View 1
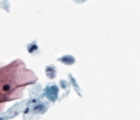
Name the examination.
Pap test, light microscopy.
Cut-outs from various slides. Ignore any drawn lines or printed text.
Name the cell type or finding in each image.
Trichomonas vaginalis. Category: organism.
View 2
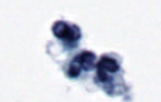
The finding here is neutrophil(s).
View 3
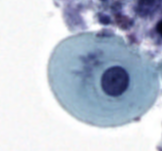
Seen here: parabasal cell(s) (category: normal cellular component).
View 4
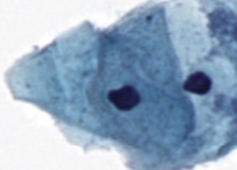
Superficial squamous cell(s). Category: normal cellular component.
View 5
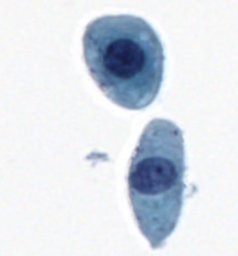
Seen here: parabasal cell(s) (category: normal cellular component).
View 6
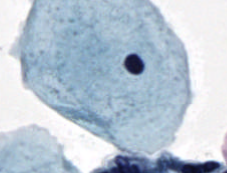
Seen here: superficial squamous cell(s) (category: normal cellular component).
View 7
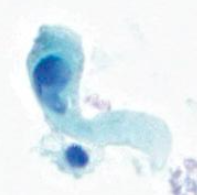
Interpretation: squamous metaplasia.
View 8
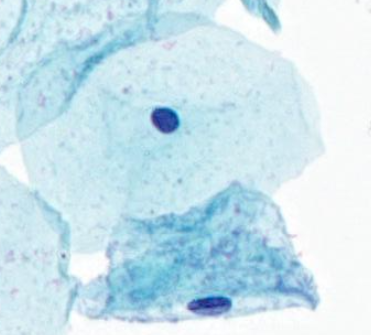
Superficial squamous cell(s).